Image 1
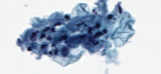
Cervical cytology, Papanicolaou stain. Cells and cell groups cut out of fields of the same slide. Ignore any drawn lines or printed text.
Finding: neutrophil(s)
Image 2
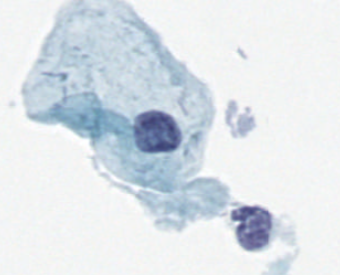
Finding: intermediate squamous cell(s)
Category: normal cellular component
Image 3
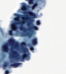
Finding: neutrophil(s)